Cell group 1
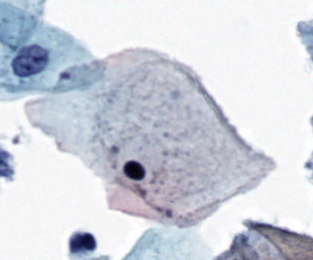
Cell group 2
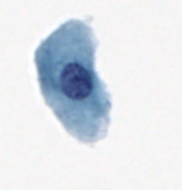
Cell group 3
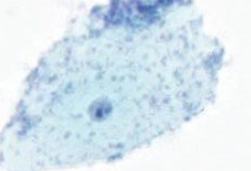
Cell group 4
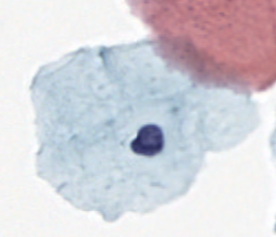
Gynecologic cytology (Pap test).
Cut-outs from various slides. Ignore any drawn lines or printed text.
Cell group 1: superficial squamous cell(s)
Cell group 2: intermediate squamous cell(s)
Cell group 3: Gardnerella vaginalis
Cell group 4: intermediate squamous cell(s)